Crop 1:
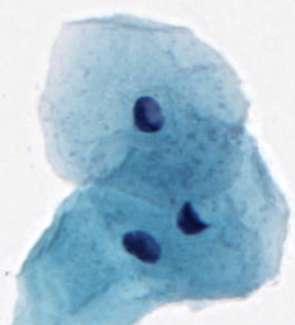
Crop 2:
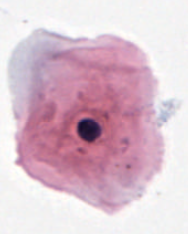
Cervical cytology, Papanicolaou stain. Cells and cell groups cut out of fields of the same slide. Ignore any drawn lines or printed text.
{"crop_1": "intermediate squamous cell(s)", "crop_2": "superficial squamous cell(s)"}